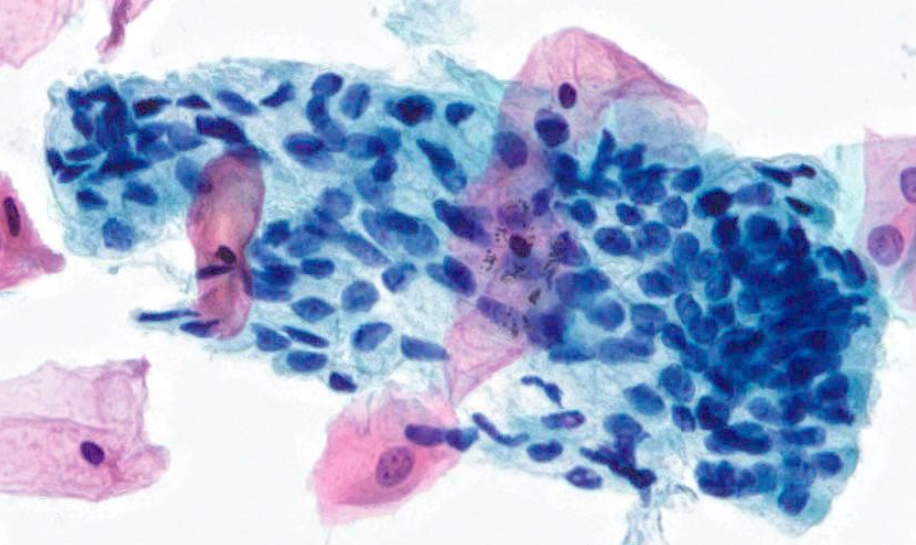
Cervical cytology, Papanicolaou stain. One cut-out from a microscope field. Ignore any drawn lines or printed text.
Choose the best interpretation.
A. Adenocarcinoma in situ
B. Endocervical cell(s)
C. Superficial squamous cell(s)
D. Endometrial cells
B. Endocervical cell(s)